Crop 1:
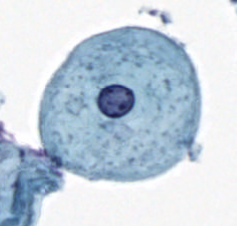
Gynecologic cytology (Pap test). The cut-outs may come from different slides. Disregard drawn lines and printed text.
Finding: parabasal cell(s)
Category: normal cellular component
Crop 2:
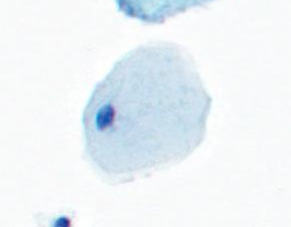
Finding: superficial squamous cell(s)
Category: normal cellular component
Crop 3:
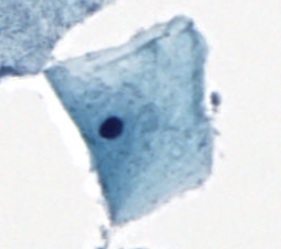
Finding: superficial squamous cell(s)
Category: normal cellular component
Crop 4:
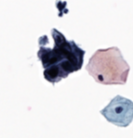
Finding: LSIL
Category: epithelial cell abnormality, squamous
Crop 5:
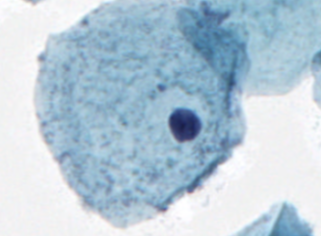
Finding: intermediate squamous cell(s)
Category: normal cellular component
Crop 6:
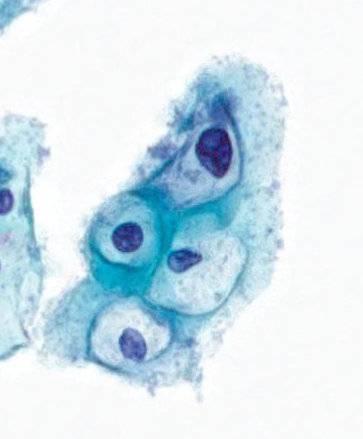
Finding: LSIL
Category: epithelial cell abnormality, squamous